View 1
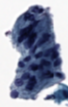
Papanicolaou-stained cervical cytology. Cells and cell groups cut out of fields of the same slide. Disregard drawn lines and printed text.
Interpretation: endocervical cell(s).
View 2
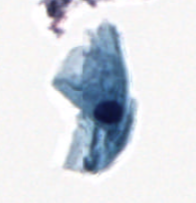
Intermediate squamous cell(s).
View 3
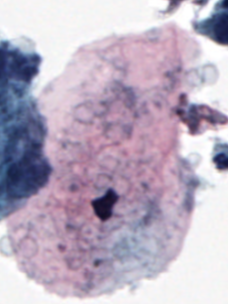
Superficial squamous cell(s).
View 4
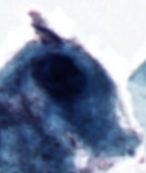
Atypical squamous cells of undetermined significance (ASC-US).